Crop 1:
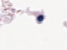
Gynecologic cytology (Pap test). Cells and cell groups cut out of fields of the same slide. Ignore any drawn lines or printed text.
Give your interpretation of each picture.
This shows lymphocyte(s).
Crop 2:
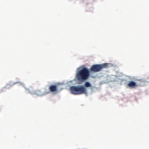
Seen here: HSIL (category: epithelial cell abnormality, squamous).
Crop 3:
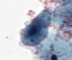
The finding here is squamous metaplasia.
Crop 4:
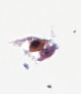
ASC-H.
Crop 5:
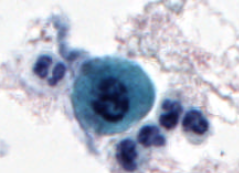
Interpretation: ASC-US.
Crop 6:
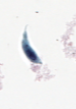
Read as ASC-H.
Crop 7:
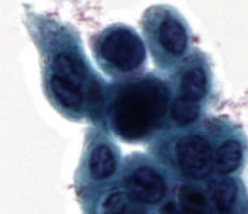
HSIL.
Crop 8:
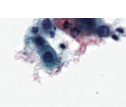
HSIL.